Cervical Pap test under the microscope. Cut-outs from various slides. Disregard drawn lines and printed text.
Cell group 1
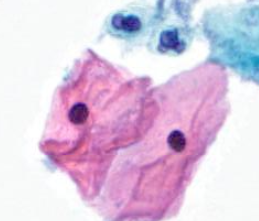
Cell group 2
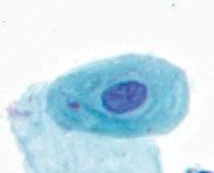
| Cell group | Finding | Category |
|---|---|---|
| 1 | superficial squamous cell(s) | normal cellular component |
| 2 | squamous metaplasia | non-neoplastic finding |